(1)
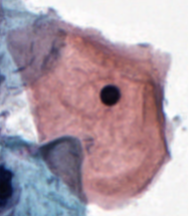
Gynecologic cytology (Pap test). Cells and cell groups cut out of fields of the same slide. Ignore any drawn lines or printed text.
Interpretation: superficial squamous cell(s).
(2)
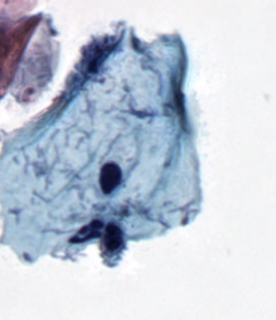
Read as intermediate squamous cell(s).
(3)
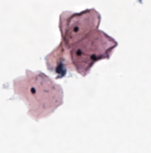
This shows superficial squamous cell(s).
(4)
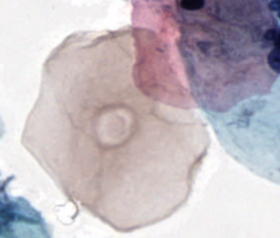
Seen here: superficial squamous cell(s) (category: normal cellular component).
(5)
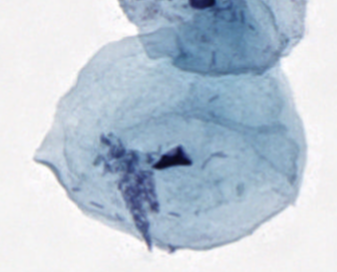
Interpretation: intermediate squamous cell(s).
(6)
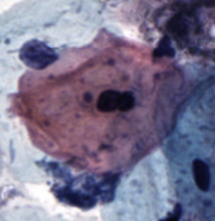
Interpretation: superficial squamous cell(s).
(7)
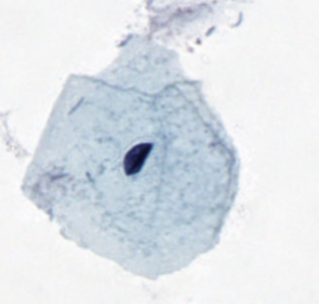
The finding here is intermediate squamous cell(s).
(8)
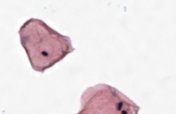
Interpretation: superficial squamous cell(s).